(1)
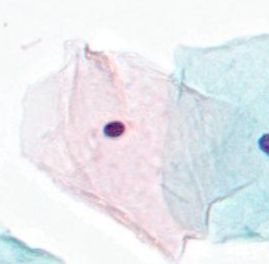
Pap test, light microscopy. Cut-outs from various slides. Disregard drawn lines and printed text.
This shows superficial squamous cell(s).
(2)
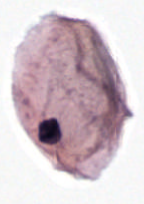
The finding here is superficial squamous cell(s).
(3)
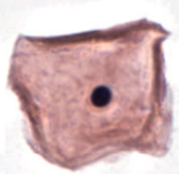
Superficial squamous cell(s). Category: normal cellular component.
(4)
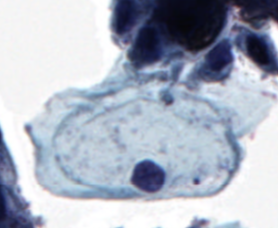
Intermediate squamous cell(s).